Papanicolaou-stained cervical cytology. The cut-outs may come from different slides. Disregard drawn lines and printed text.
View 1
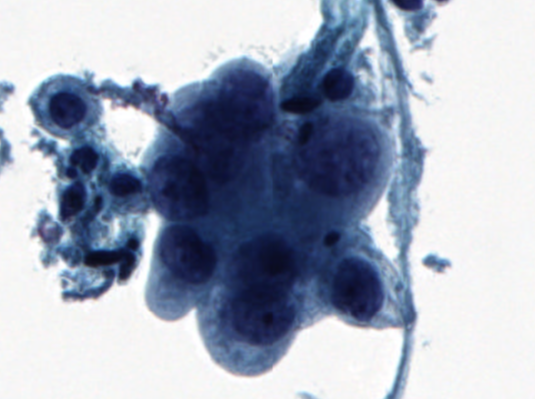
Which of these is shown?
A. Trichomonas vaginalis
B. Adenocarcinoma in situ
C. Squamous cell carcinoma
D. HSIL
B. Adenocarcinoma in situ
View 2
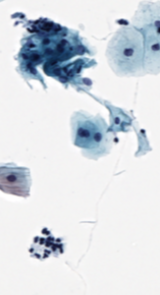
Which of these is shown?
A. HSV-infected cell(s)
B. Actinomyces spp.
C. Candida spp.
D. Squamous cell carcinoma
C. Candida spp.
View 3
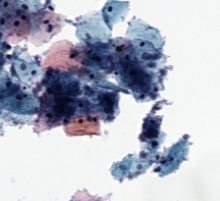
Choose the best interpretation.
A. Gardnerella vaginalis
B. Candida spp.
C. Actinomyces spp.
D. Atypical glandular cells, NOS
A. Gardnerella vaginalis